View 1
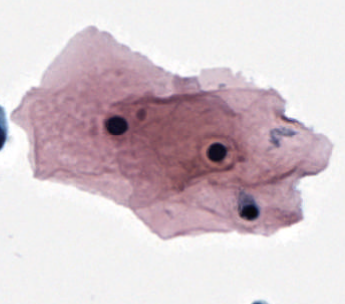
Pap test, light microscopy.
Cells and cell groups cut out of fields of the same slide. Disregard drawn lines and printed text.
{"finding": "superficial squamous cell(s)", "category": "normal cellular component"}
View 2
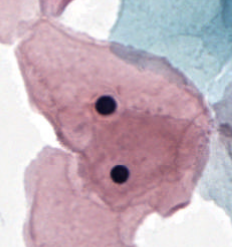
{"finding": "superficial squamous cell(s)", "category": "normal cellular component"}
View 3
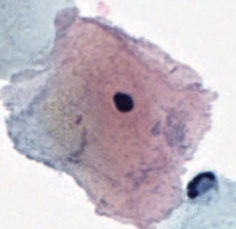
{"finding": "superficial squamous cell(s)", "category": "normal cellular component"}
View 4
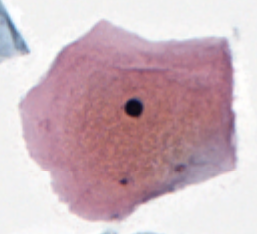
{"finding": "superficial squamous cell(s)", "category": "normal cellular component"}
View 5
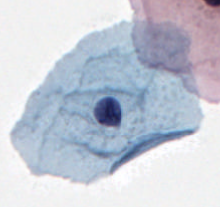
{"finding": "intermediate squamous cell(s)", "category": "normal cellular component"}
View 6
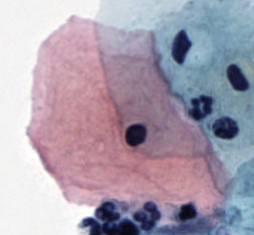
{"finding": "superficial squamous cell(s)", "category": "normal cellular component"}
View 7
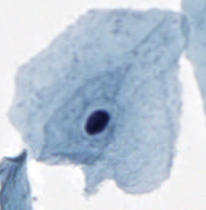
{"finding": "intermediate squamous cell(s)", "category": "normal cellular component"}
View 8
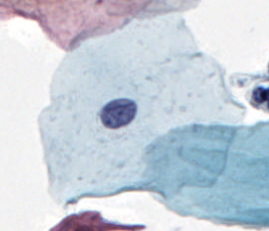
{"finding": "intermediate squamous cell(s)", "category": "normal cellular component"}